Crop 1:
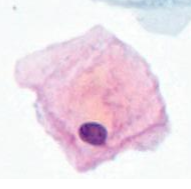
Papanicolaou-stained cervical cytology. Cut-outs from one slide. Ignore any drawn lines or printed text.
{"finding": "superficial squamous cell(s)", "category": "normal cellular component"}
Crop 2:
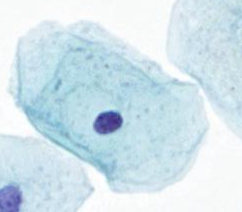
{"finding": "intermediate squamous cell(s)", "category": "normal cellular component"}
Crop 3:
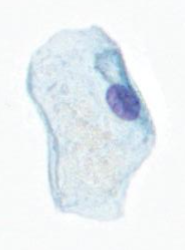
{"finding": "intermediate squamous cell(s)", "category": "normal cellular component"}
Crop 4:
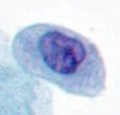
{"finding": "ASC-H", "category": "epithelial cell abnormality, squamous"}
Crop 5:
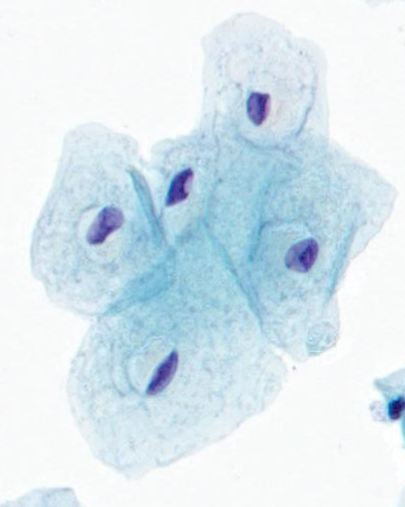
{"finding": "intermediate squamous cell(s)", "category": "normal cellular component"}